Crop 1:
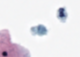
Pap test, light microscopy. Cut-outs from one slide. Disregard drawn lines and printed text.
{"finding": "Trichomonas vaginalis", "category": "organism"}
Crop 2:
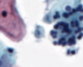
{"finding": "Trichomonas vaginalis", "category": "organism"}
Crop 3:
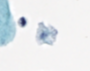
{"finding": "Trichomonas vaginalis", "category": "organism"}
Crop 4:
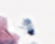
{"finding": "Trichomonas vaginalis", "category": "organism"}
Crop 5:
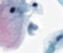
{"finding": "Trichomonas vaginalis", "category": "organism"}